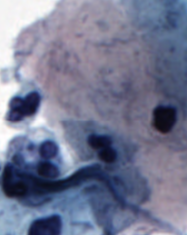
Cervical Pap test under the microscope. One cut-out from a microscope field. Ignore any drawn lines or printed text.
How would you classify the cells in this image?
The finding here is superficial squamous cell(s).